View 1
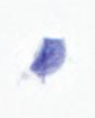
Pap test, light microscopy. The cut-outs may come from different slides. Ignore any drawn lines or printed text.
Read as lymphocyte(s).
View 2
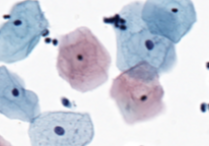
Seen here: superficial squamous cell(s) (category: normal cellular component).
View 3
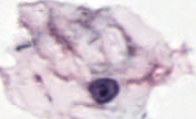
Seen here: superficial squamous cell(s) (category: normal cellular component).
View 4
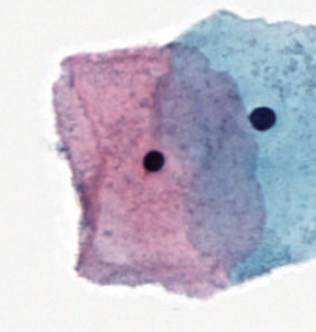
Superficial squamous cell(s). Category: normal cellular component.
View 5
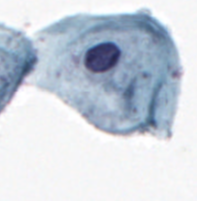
Seen here: intermediate squamous cell(s) (category: normal cellular component).